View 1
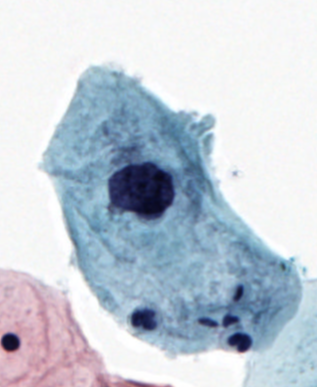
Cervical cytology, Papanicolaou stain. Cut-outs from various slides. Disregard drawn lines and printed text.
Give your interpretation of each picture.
Interpretation: low-grade squamous intraepithelial lesion (LSIL).
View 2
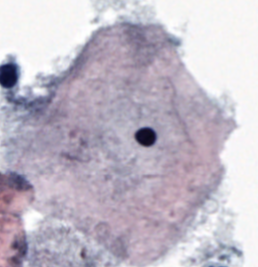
Superficial squamous cell(s). Category: normal cellular component.